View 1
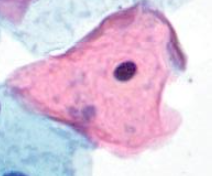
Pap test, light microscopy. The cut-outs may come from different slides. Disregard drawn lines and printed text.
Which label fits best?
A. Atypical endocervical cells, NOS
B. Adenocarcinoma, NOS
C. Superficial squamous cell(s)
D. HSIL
C. Superficial squamous cell(s)
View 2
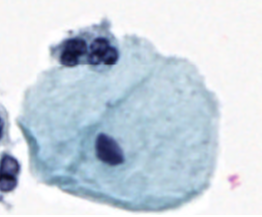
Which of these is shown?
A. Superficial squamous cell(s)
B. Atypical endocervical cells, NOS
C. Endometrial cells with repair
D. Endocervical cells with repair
A. Superficial squamous cell(s)
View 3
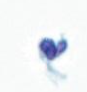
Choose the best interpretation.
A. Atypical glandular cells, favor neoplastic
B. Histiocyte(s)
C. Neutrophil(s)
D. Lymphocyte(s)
C. Neutrophil(s)